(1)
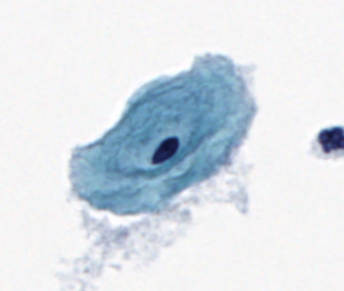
Cervical cytology, Papanicolaou stain.
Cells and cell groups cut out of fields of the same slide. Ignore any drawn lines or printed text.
Finding: superficial squamous cell(s)
Category: normal cellular component
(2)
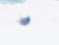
Finding: Trichomonas vaginalis
Category: organism
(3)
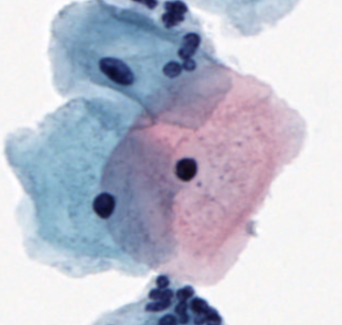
Finding: superficial squamous cell(s)
Category: normal cellular component